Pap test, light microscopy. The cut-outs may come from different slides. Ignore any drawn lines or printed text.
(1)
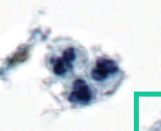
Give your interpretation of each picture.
The finding here is neutrophil(s).
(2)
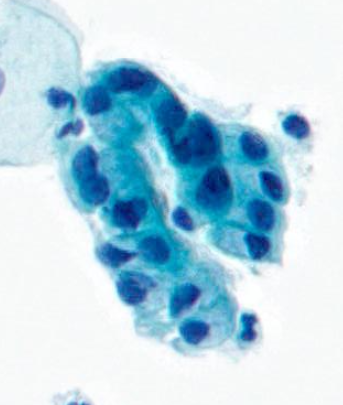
Read as endocervical cell(s).
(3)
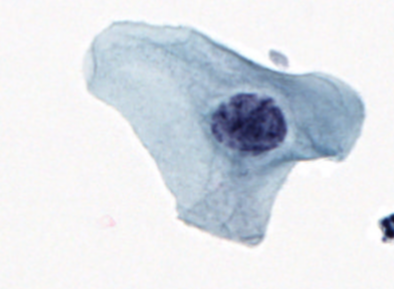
Read as low-grade squamous intraepithelial lesion (LSIL).
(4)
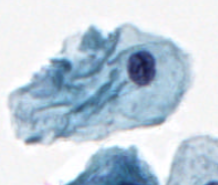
Read as intermediate squamous cell(s).